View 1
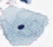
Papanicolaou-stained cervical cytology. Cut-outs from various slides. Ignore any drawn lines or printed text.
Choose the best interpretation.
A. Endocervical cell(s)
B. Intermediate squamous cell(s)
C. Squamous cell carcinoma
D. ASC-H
B. Intermediate squamous cell(s)
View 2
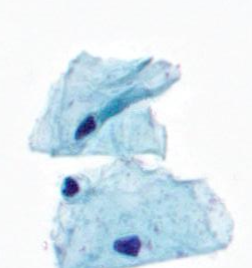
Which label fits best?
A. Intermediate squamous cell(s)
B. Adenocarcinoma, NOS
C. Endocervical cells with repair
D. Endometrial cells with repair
A. Intermediate squamous cell(s)